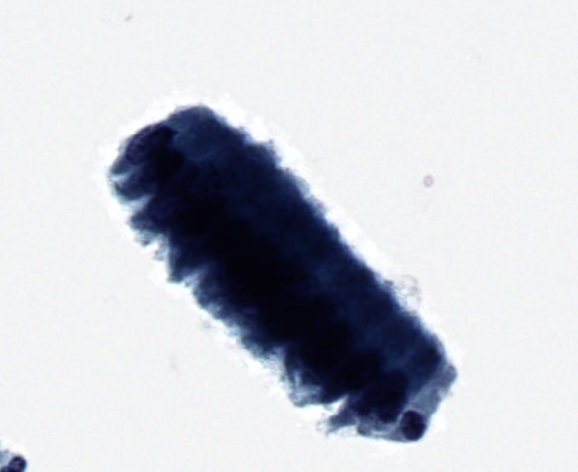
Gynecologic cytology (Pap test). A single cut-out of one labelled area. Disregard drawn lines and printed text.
The finding here is endocervical glandular cell(s).